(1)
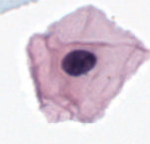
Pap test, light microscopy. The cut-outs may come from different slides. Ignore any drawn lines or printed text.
Intermediate squamous cell(s).
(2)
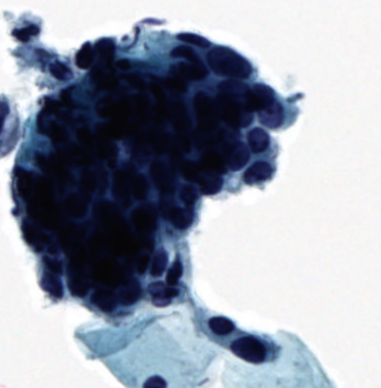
Endocervical cell(s).
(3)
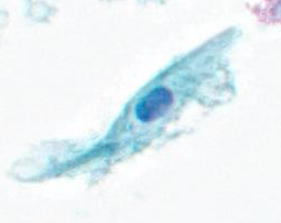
Read as intermediate squamous cell(s).
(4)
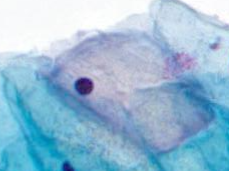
Superficial squamous cell(s). Category: normal cellular component.
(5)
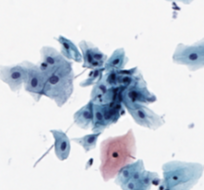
Seen here: fungal organisms morphologically consistent with Candida spp. (category: organism).
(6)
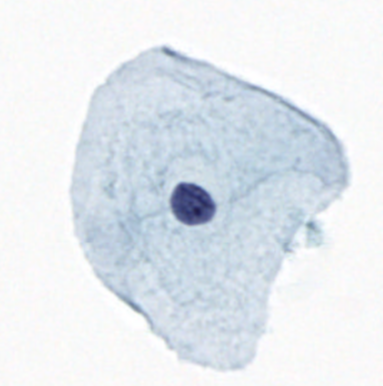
Interpretation: intermediate squamous cell(s).